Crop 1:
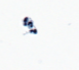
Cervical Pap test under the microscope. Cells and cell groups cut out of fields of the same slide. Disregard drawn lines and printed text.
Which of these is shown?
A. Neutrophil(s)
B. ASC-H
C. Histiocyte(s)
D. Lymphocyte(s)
A. Neutrophil(s)
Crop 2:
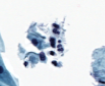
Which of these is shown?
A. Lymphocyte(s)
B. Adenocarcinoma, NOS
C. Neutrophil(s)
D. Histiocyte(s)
C. Neutrophil(s)
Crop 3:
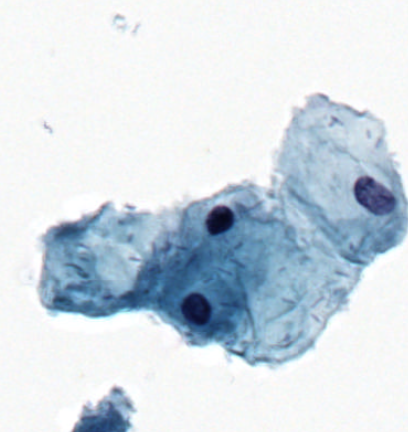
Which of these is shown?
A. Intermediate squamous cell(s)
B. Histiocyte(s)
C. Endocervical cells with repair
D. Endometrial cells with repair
A. Intermediate squamous cell(s)